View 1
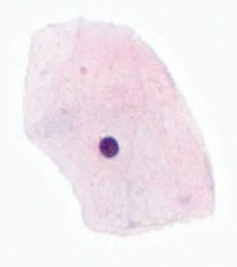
Cervical cytology, Papanicolaou stain.
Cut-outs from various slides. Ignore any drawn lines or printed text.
Superficial squamous cell(s).
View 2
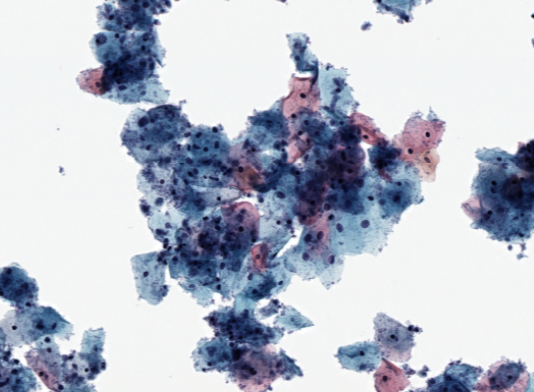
Interpretation: shift in flora suggestive of bacterial vaginosis.
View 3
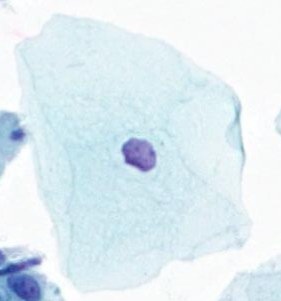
This shows intermediate squamous cell(s).